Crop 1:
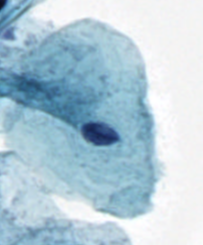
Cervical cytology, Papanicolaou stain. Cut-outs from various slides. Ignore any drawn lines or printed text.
Read as intermediate squamous cell(s).
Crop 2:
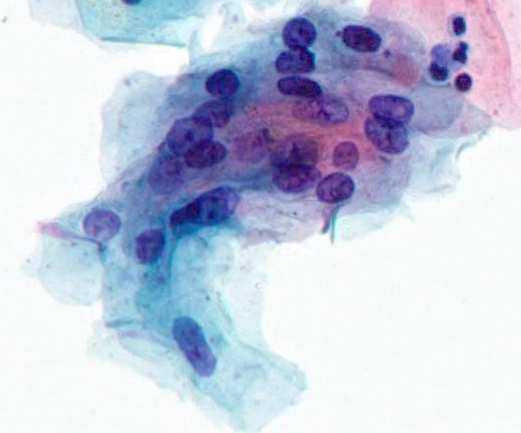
Read as atypical squamous cells of undetermined significance (ASC-US).
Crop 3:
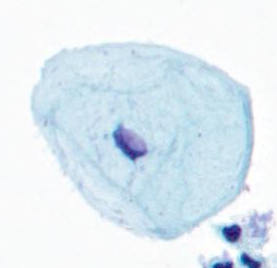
Seen here: intermediate squamous cell(s) (category: normal cellular component).